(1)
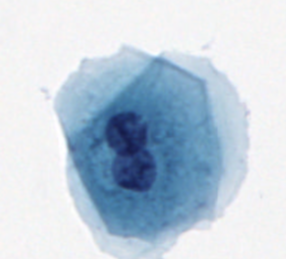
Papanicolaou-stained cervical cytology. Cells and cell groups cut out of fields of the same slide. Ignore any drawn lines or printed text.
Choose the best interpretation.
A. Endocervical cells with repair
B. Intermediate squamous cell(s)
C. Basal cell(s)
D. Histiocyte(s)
B. Intermediate squamous cell(s)
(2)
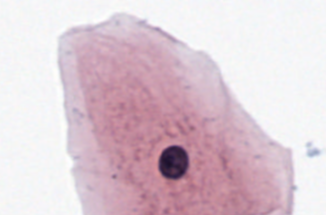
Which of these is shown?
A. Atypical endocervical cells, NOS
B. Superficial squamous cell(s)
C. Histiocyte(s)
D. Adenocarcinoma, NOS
B. Superficial squamous cell(s)
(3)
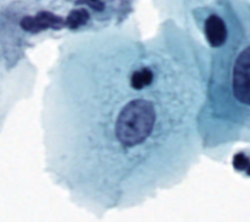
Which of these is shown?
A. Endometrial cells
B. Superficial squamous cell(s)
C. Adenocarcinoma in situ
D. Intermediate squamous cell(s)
D. Intermediate squamous cell(s)